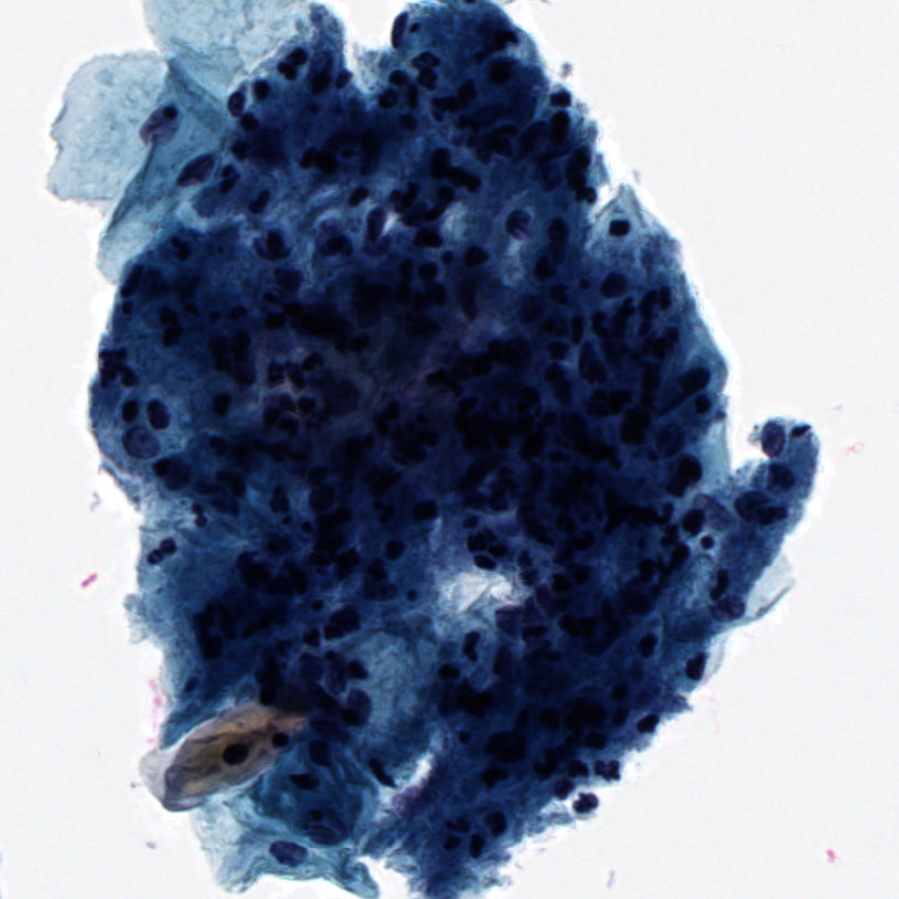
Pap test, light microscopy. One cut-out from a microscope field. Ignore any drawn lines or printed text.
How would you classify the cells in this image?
Interpretation: atypical squamous cells, cannot exclude HSIL (ASC-H).